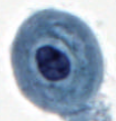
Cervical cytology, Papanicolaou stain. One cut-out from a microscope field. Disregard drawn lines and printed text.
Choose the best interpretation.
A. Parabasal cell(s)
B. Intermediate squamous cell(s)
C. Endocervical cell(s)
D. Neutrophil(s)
A. Parabasal cell(s)